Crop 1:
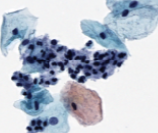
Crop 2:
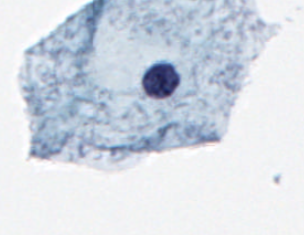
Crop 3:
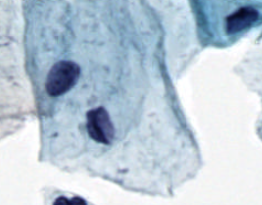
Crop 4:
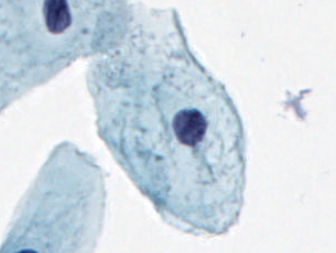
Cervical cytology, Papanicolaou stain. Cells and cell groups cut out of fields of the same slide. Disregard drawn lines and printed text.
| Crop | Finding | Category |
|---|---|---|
| 1 | neutrophil(s) | - |
| 2 | superficial squamous cell(s) | normal cellular component |
| 3 | intermediate squamous cell(s) | normal cellular component |
| 4 | intermediate squamous cell(s) | normal cellular component |